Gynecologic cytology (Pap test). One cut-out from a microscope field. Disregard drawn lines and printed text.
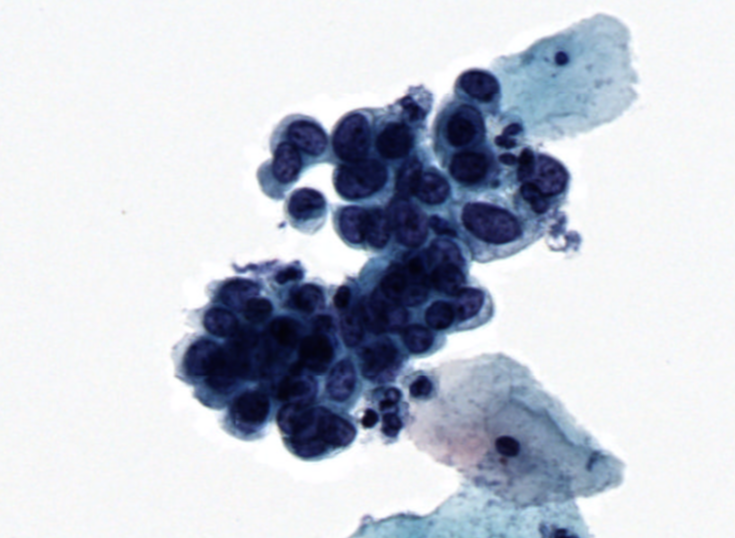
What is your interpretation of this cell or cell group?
The finding here is HSIL.